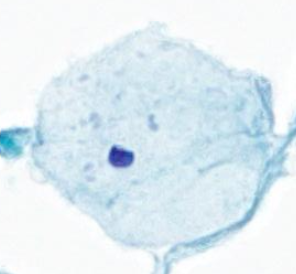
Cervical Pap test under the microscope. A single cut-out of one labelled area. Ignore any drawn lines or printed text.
Finding: superficial squamous cell(s)
Category: normal cellular component